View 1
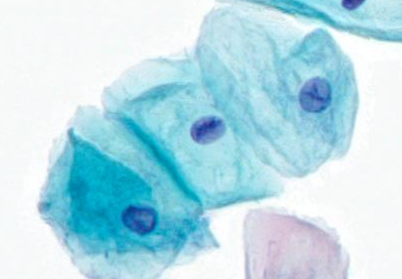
Cervical cytology, Papanicolaou stain.
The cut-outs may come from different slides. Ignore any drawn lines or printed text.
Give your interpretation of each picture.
Intermediate squamous cell(s).
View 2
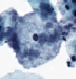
The finding here is Gardnerella vaginalis.
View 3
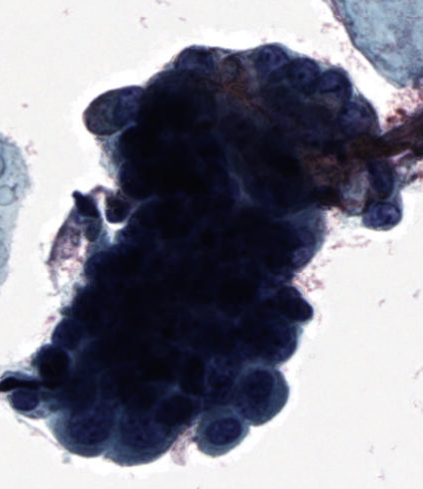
Atypical glandular cells, NOS.
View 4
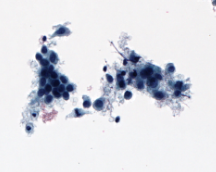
High-grade squamous intraepithelial lesion (HSIL). Category: epithelial cell abnormality, squamous.